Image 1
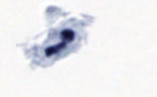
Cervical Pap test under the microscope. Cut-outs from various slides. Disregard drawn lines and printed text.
Neutrophil(s).
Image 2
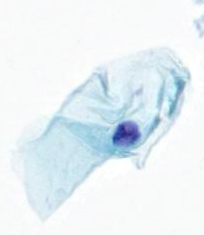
Seen here: ASC-US (category: epithelial cell abnormality, squamous).
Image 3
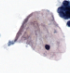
Superficial squamous cell(s).
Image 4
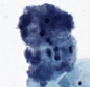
The finding here is shift in flora suggestive of bacterial vaginosis.
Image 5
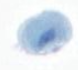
This shows Trichomonas vaginalis.
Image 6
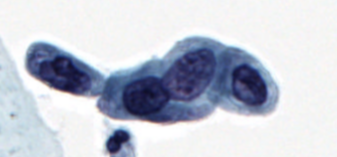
HSIL. Category: epithelial cell abnormality, squamous.
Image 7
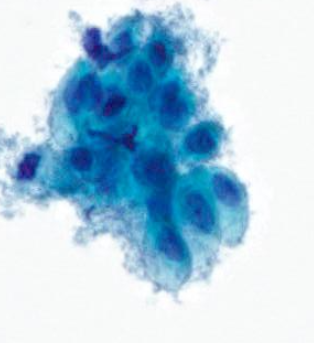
The finding here is parabasal cell(s).
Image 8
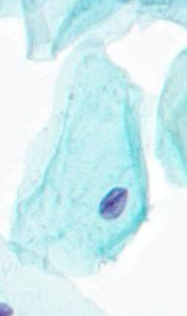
Interpretation: intermediate squamous cell(s).